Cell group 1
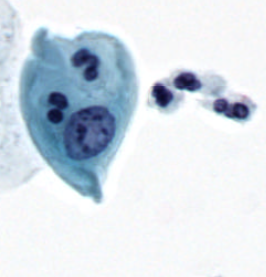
Pap test, light microscopy.
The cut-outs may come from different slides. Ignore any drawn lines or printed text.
{"finding": "ASC-US", "category": "epithelial cell abnormality, squamous"}
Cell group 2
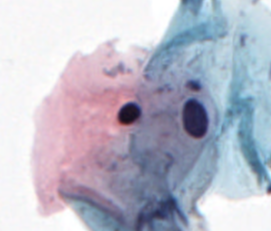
{"finding": "superficial squamous cell(s)", "category": "normal cellular component"}
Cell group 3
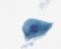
{"finding": "squamous metaplasia", "category": "non-neoplastic finding"}
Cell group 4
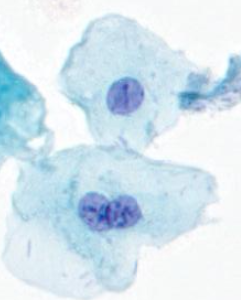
{"finding": "intermediate squamous cell(s)", "category": "normal cellular component"}
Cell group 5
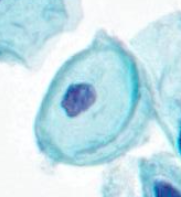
{"finding": "squamous metaplasia", "category": "non-neoplastic finding"}
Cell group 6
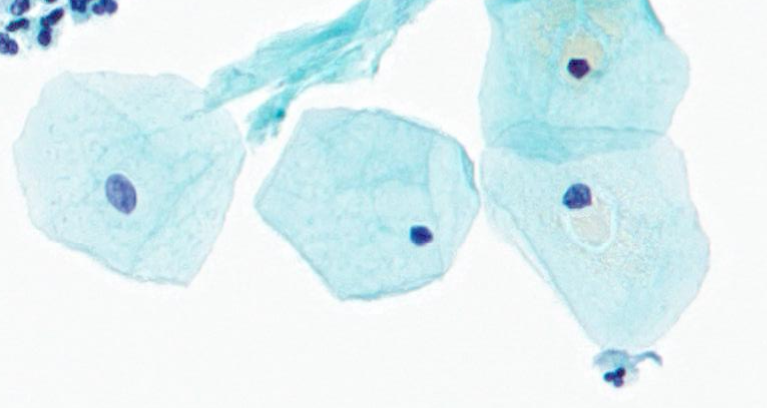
{"finding": "intermediate squamous cell(s)", "category": "normal cellular component"}